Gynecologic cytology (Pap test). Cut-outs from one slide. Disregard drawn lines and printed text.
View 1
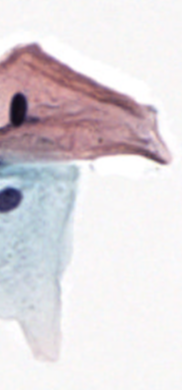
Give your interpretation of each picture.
Read as superficial squamous cell(s).
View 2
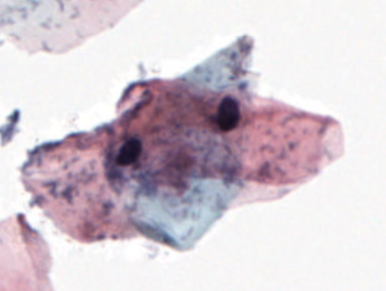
This shows superficial squamous cell(s).
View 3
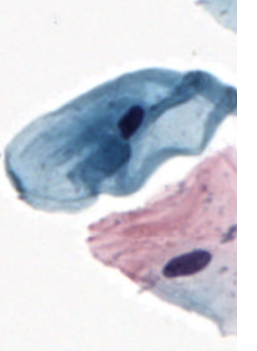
This shows superficial squamous cell(s).
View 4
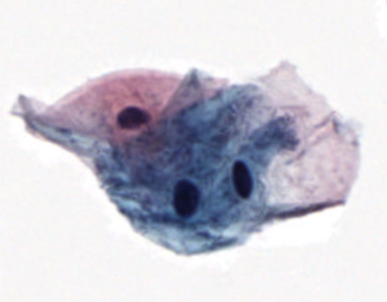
Seen here: superficial squamous cell(s) (category: normal cellular component).
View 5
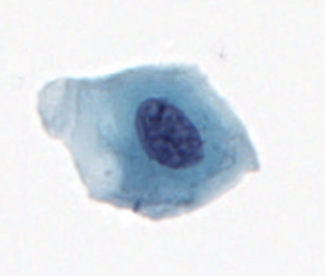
Atypical squamous cells of undetermined significance (ASC-US). Category: epithelial cell abnormality, squamous.
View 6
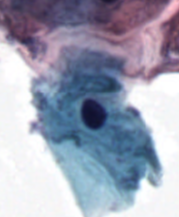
The finding here is superficial squamous cell(s).